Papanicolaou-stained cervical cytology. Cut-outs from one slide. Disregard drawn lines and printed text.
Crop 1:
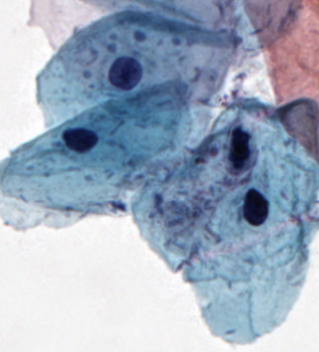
Intermediate squamous cell(s). Category: normal cellular component.
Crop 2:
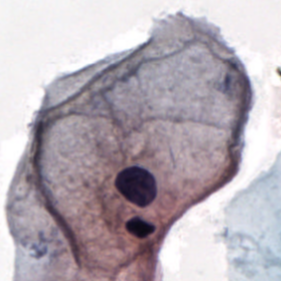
Superficial squamous cell(s). Category: normal cellular component.
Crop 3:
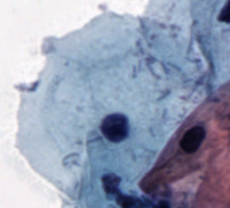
Interpretation: intermediate squamous cell(s).
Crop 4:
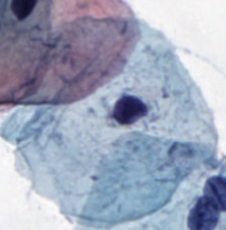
Intermediate squamous cell(s).
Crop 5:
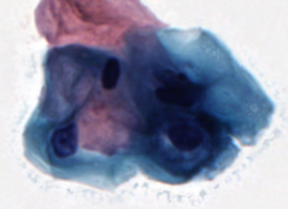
Seen here: atypical squamous cells of undetermined significance (ASC-US) (category: epithelial cell abnormality, squamous).
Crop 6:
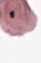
Superficial squamous cell(s).